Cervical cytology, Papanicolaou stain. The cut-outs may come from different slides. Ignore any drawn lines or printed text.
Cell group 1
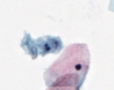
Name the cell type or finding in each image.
Seen here: Trichomonas vaginalis (category: organism).
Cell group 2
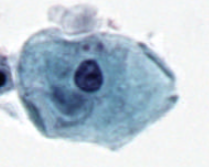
Seen here: intermediate squamous cell(s) (category: normal cellular component).
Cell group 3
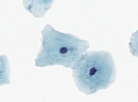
The finding here is superficial squamous cell(s).
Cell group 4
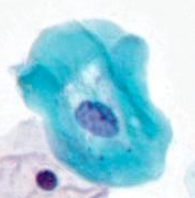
Atypical squamous cells of undetermined significance (ASC-US). Category: epithelial cell abnormality, squamous.
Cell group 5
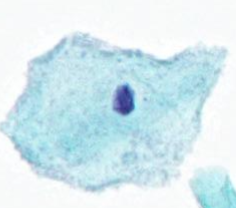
Intermediate squamous cell(s). Category: normal cellular component.
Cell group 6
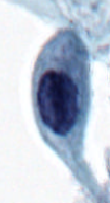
Seen here: HSIL (category: epithelial cell abnormality, squamous).